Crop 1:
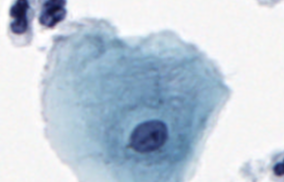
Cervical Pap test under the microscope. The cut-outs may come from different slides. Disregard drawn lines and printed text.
Finding: intermediate squamous cell(s)
Category: normal cellular component
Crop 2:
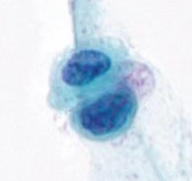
Finding: HSV-infected cell(s)
Category: organism
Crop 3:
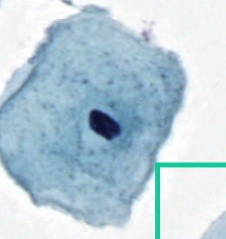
Finding: intermediate squamous cell(s)
Category: normal cellular component
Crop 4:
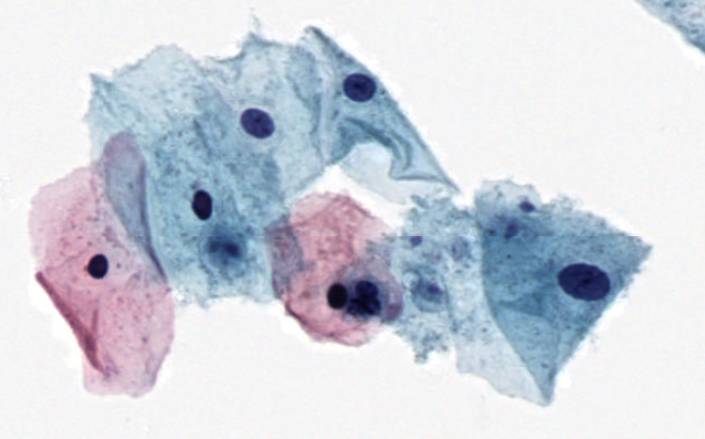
Finding: shift in flora suggestive of bacterial vaginosis
Category: organism
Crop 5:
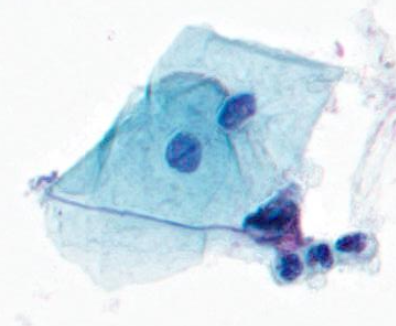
Finding: intermediate squamous cell(s)
Category: normal cellular component
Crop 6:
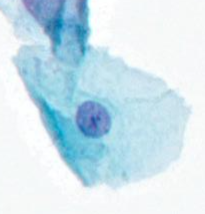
Finding: intermediate squamous cell(s)
Category: normal cellular component